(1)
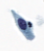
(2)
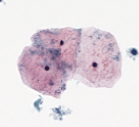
Cervical cytology, Papanicolaou stain.
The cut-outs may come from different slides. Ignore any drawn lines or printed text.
Image 1: squamous metaplasia
Image 2: superficial squamous cell(s)